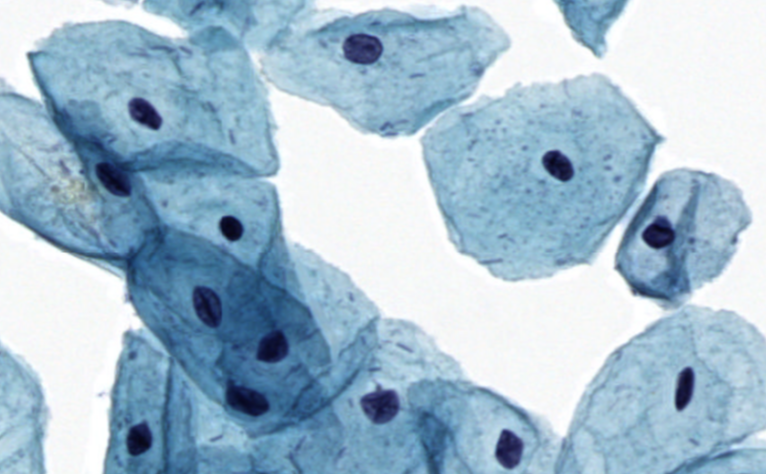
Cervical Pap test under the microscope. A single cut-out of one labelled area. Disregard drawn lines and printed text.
Read as intermediate squamous cell(s).